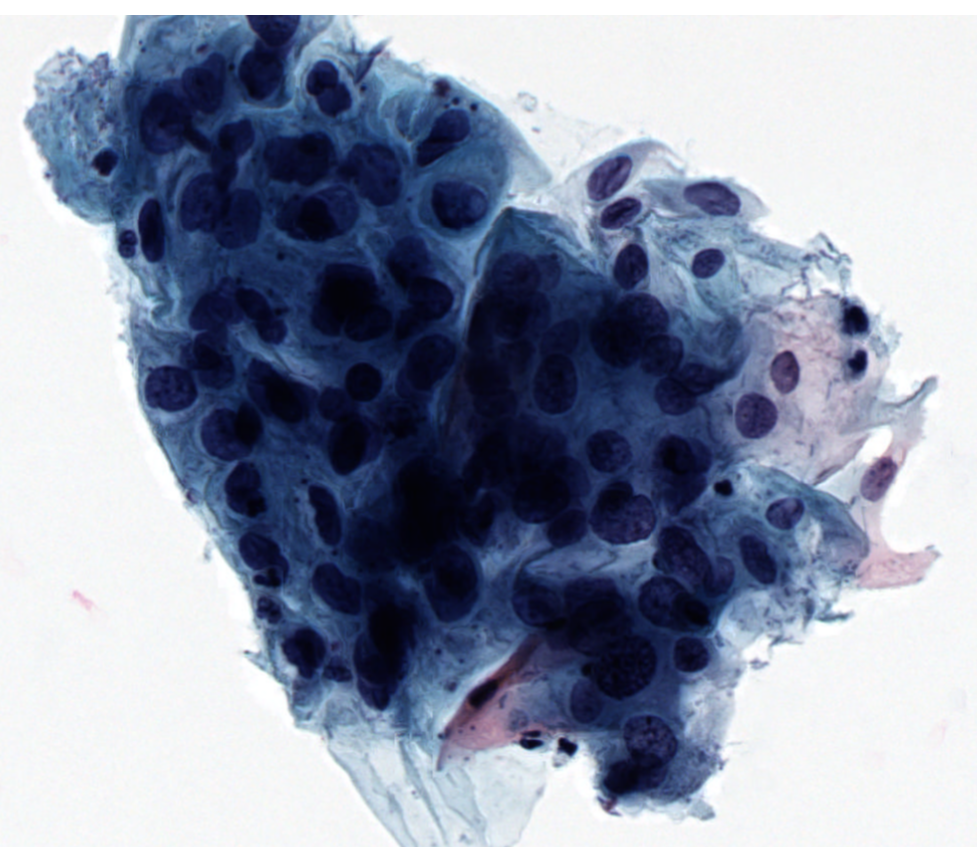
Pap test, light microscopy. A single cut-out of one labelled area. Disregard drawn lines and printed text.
{"finding": "HSIL", "category": "epithelial cell abnormality, squamous"}